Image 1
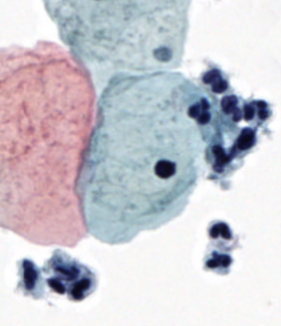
Cervical cytology, Papanicolaou stain.
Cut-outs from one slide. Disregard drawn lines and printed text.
Read as superficial squamous cell(s).
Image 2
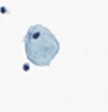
This shows intermediate squamous cell(s).
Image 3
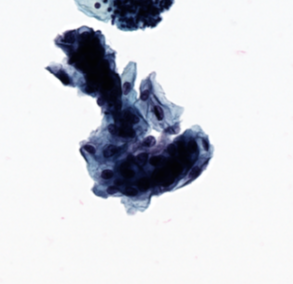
Low-grade squamous intraepithelial lesion (LSIL).
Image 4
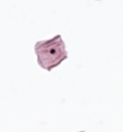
Seen here: superficial squamous cell(s) (category: normal cellular component).